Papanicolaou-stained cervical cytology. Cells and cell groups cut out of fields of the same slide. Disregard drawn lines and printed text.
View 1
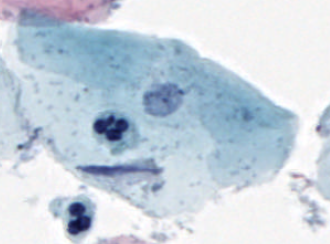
Finding: intermediate squamous cell(s)
Category: normal cellular component
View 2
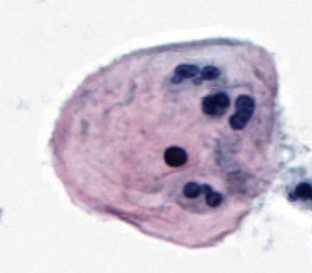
Finding: superficial squamous cell(s)
Category: normal cellular component
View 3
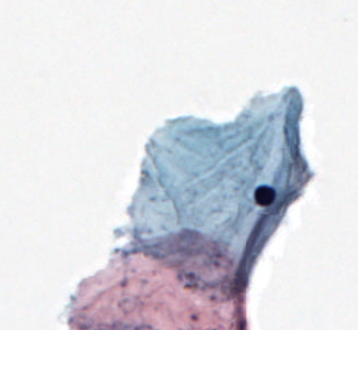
Finding: superficial squamous cell(s)
Category: normal cellular component
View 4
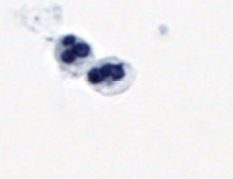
Finding: neutrophil(s)
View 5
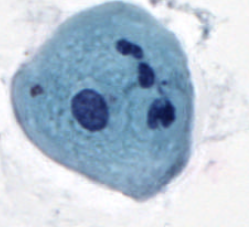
Finding: intermediate squamous cell(s)
Category: normal cellular component